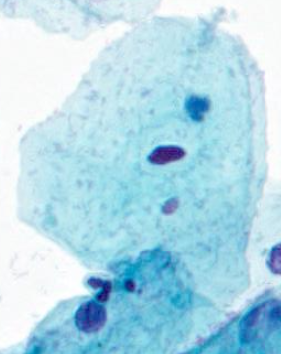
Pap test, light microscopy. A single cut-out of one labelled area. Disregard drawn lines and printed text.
Finding: superficial squamous cell(s)
Category: normal cellular component